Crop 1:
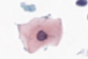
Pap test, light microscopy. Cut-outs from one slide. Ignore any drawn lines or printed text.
{"finding": "keratotic change", "category": "non-neoplastic finding"}
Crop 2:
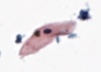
{"finding": "keratotic change", "category": "non-neoplastic finding"}